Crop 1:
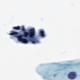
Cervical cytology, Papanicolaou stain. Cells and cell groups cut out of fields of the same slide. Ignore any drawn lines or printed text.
Read as polymorphonuclear neutrophil(s).
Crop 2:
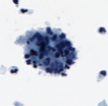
Read as polymorphonuclear neutrophil(s).
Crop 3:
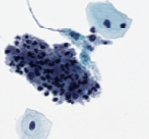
This shows polymorphonuclear neutrophil(s).
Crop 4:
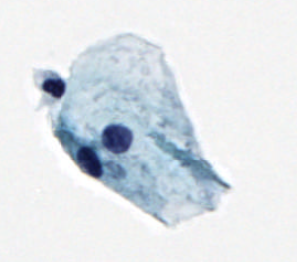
The finding here is superficial squamous cell(s).
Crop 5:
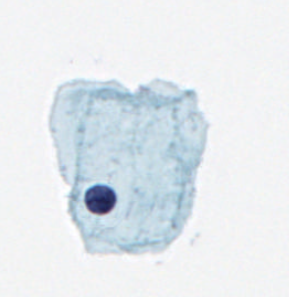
Read as intermediate squamous cell(s).